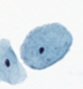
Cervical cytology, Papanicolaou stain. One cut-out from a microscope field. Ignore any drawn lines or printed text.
This shows superficial squamous cell(s).